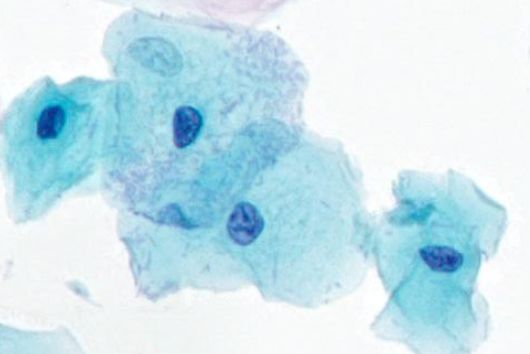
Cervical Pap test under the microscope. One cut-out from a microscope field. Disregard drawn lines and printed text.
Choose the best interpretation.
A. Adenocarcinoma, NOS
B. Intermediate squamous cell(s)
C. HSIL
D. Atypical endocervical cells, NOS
B. Intermediate squamous cell(s)